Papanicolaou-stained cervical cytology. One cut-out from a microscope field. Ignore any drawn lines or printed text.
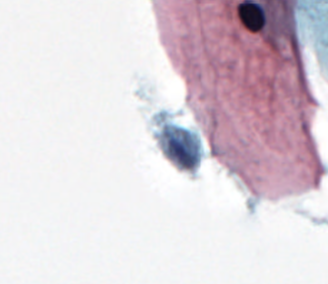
Finding: Trichomonas vaginalis
Category: organism